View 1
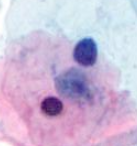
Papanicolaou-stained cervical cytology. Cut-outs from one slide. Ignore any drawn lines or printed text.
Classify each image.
Seen here: Trichomonas vaginalis (category: organism).
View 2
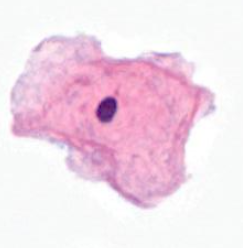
Superficial squamous cell(s).
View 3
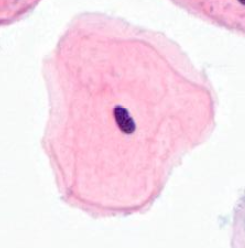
Interpretation: superficial squamous cell(s).
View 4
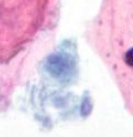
This shows Trichomonas vaginalis.
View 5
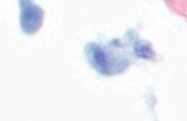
Seen here: Trichomonas vaginalis (category: organism).